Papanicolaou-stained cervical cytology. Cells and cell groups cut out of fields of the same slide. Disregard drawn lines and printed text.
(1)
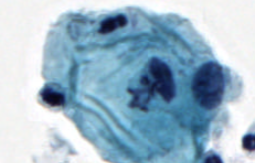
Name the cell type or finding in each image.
Intermediate squamous cell(s).
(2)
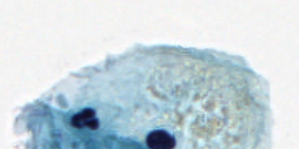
The finding here is superficial squamous cell(s).
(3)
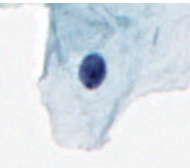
The finding here is intermediate squamous cell(s).
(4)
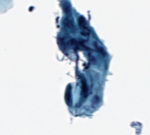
Interpretation: atypical squamous cells of undetermined significance (ASC-US).
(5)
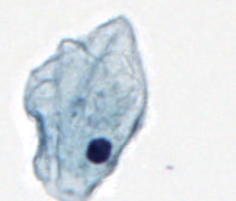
Read as superficial squamous cell(s).
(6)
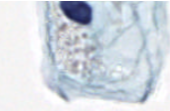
The finding here is intermediate squamous cell(s).
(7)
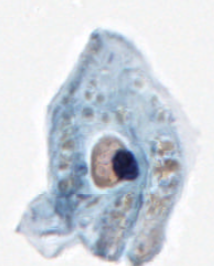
Superficial squamous cell(s). Category: normal cellular component.
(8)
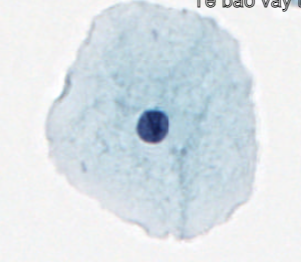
Interpretation: superficial squamous cell(s).